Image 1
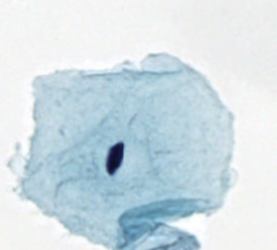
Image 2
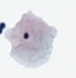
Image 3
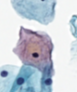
Gynecologic cytology (Pap test).
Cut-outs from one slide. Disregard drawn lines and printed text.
{"image_1": "superficial squamous cell(s)", "image_2": "superficial squamous cell(s)", "image_3": "superficial squamous cell(s)"}